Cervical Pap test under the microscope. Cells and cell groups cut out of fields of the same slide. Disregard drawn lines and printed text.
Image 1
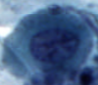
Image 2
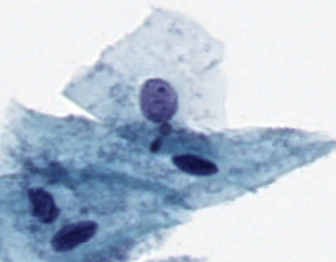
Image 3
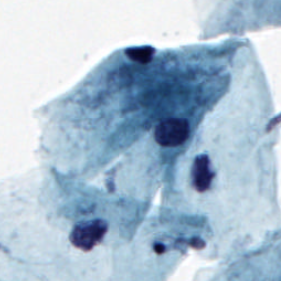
Image 1: squamous metaplasia
Image 2: Candida spp.
Image 3: Candida spp.